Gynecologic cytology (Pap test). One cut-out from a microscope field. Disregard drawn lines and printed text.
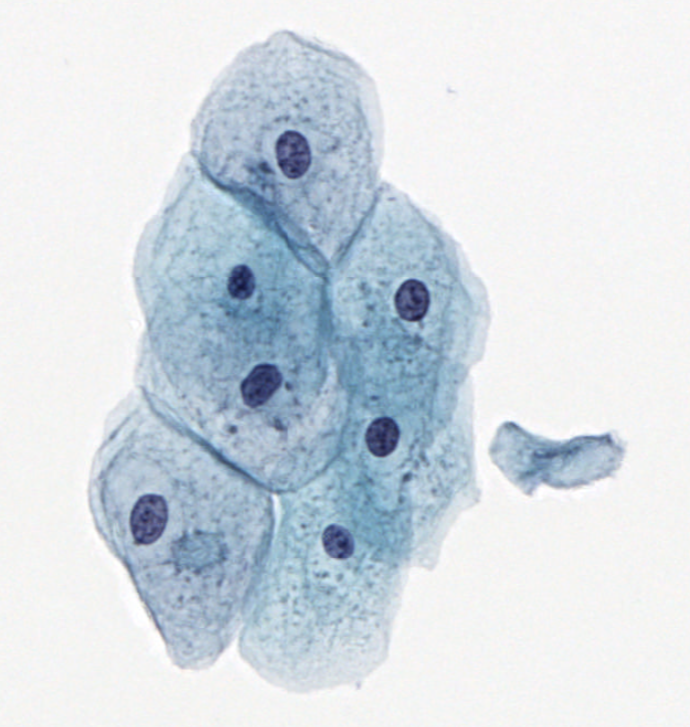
Intermediate squamous cell(s).